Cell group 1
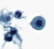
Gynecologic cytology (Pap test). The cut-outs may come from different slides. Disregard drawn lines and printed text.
Interpretation: parabasal cell(s).
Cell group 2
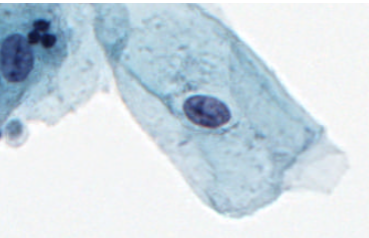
Intermediate squamous cell(s). Category: normal cellular component.
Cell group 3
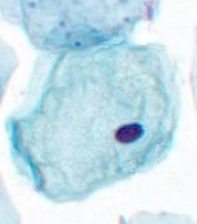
The finding here is superficial squamous cell(s).
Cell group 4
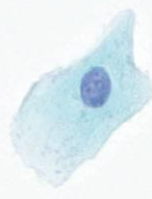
Read as intermediate squamous cell(s).
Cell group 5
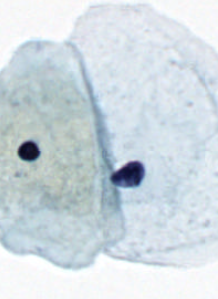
Superficial squamous cell(s).
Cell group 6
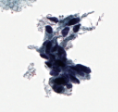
High-grade squamous intraepithelial lesion (HSIL). Category: epithelial cell abnormality, squamous.
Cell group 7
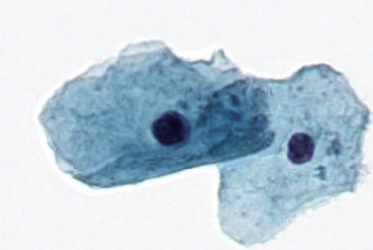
The finding here is intermediate squamous cell(s).
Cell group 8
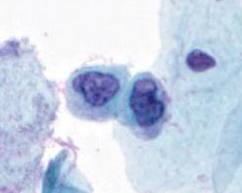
Seen here: cellular changes consistent with herpes simplex virus (category: organism).